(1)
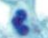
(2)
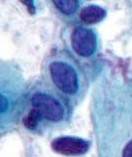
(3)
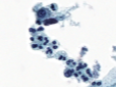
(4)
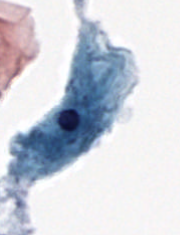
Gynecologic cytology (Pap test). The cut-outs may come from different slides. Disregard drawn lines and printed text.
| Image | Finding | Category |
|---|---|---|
| 1 | neutrophil(s) | - |
| 2 | high-grade squamous intraepithelial lesion (HSIL) | epithelial cell abnormality, squamous |
| 3 | neutrophil(s) | - |
| 4 | intermediate squamous cell(s) | normal cellular component |